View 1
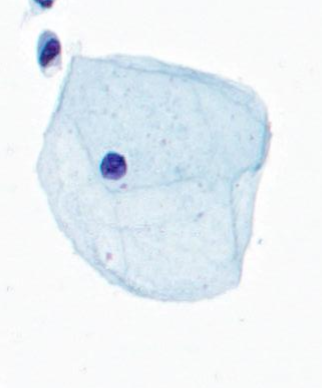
Papanicolaou-stained cervical cytology.
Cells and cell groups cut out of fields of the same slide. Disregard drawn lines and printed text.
Finding: intermediate squamous cell(s)
Category: normal cellular component
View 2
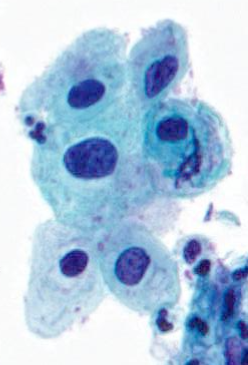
Finding: atypical squamous cells of undetermined significance (ASC-US)
Category: epithelial cell abnormality, squamous
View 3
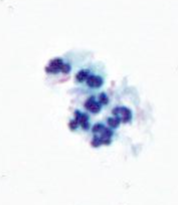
Finding: polymorphonuclear neutrophil(s)
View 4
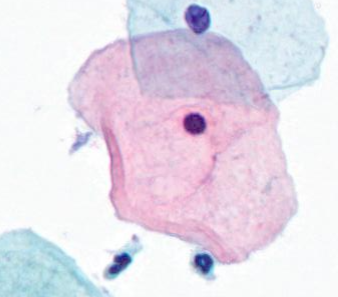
Finding: superficial squamous cell(s)
Category: normal cellular component